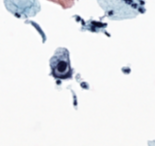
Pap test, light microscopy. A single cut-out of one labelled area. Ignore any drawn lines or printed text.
LSIL. Category: epithelial cell abnormality, squamous.